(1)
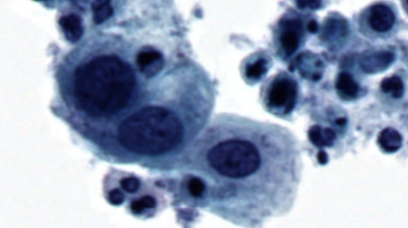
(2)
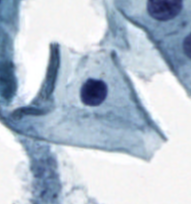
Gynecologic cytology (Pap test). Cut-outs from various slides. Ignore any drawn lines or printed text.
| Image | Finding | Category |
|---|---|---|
| 1 | atypical squamous cells, cannot exclude HSIL (ASC-H) | epithelial cell abnormality, squamous |
| 2 | superficial squamous cell(s) | normal cellular component |